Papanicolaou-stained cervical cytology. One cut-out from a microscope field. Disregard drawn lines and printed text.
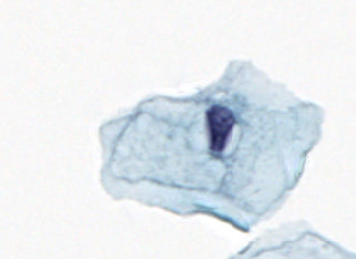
Finding: intermediate squamous cell(s)
Category: normal cellular component